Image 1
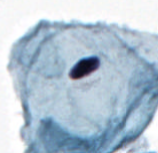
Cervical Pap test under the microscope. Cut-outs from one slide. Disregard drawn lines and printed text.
Superficial squamous cell(s). Category: normal cellular component.
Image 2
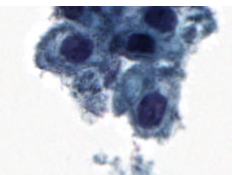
This shows low-grade squamous intraepithelial lesion (LSIL).
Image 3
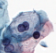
Seen here: low-grade squamous intraepithelial lesion (LSIL) (category: epithelial cell abnormality, squamous).
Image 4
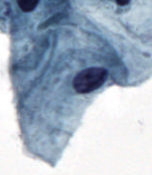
Read as intermediate squamous cell(s).
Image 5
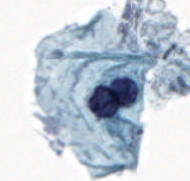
Seen here: low-grade squamous intraepithelial lesion (LSIL) (category: epithelial cell abnormality, squamous).
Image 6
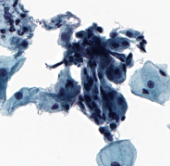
ASC-US.